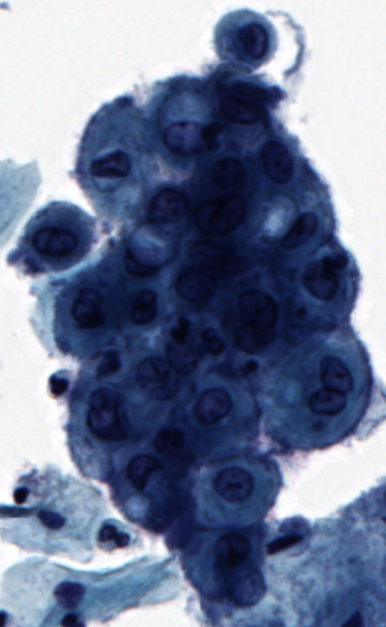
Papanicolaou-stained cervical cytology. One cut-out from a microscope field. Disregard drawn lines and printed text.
Read as endocervical glandular cell(s).